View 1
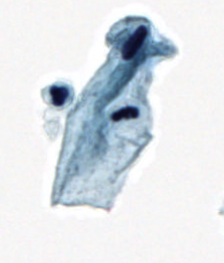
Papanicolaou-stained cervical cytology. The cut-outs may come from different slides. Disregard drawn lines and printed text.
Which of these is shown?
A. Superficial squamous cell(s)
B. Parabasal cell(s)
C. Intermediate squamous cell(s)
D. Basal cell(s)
C. Intermediate squamous cell(s)
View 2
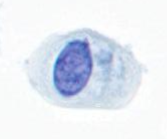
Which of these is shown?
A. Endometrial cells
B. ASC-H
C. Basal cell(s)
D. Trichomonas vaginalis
B. ASC-H
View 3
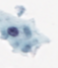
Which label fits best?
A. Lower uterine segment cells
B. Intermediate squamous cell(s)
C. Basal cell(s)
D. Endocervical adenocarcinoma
B. Intermediate squamous cell(s)